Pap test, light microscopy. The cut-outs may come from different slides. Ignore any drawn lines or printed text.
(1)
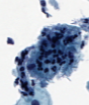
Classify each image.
This shows polymorphonuclear neutrophil(s).
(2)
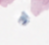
Read as Trichomonas vaginalis.
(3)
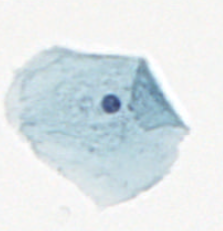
Read as superficial squamous cell(s).
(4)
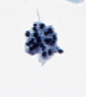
Read as polymorphonuclear neutrophil(s).
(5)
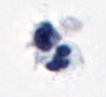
The finding here is polymorphonuclear neutrophil(s).
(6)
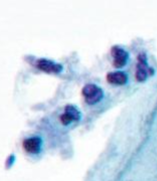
The finding here is polymorphonuclear neutrophil(s).
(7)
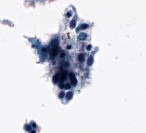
The finding here is atypical squamous cells, cannot exclude HSIL (ASC-H).
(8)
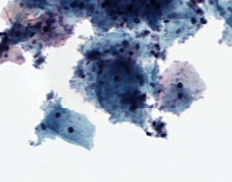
Interpretation: Gardnerella vaginalis.